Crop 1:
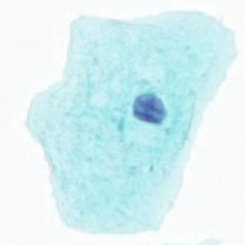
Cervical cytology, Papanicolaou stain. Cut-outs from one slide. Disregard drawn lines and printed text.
The finding here is intermediate squamous cell(s).
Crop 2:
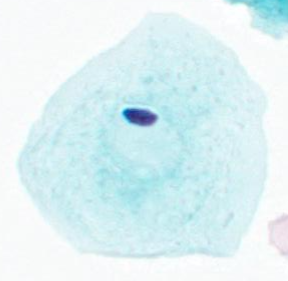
This shows superficial squamous cell(s).
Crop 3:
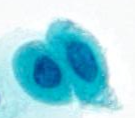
This shows squamous metaplasia.
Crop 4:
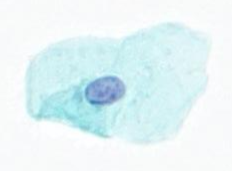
Read as intermediate squamous cell(s).